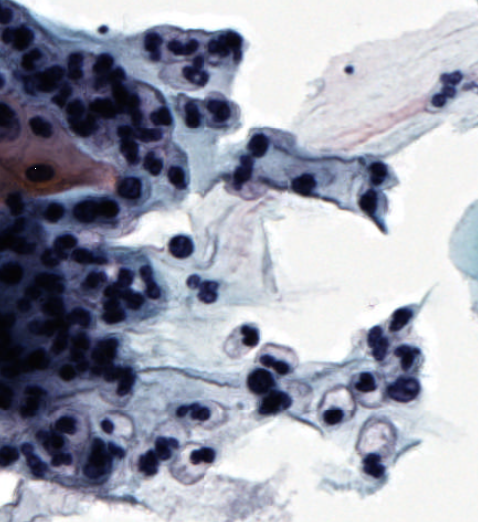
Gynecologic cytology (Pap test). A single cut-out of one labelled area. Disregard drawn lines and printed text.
This shows polymorphonuclear neutrophil(s).